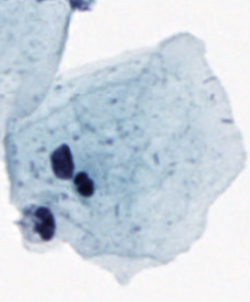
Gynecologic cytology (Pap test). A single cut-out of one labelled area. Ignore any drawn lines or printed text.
Interpretation: superficial squamous cell(s).